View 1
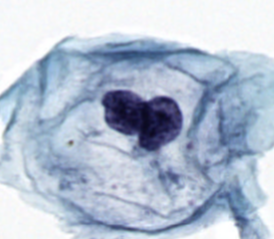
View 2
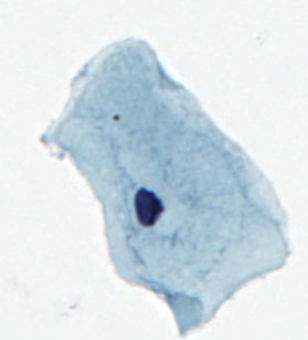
Papanicolaou-stained cervical cytology.
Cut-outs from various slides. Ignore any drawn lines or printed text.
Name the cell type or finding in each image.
View 1: squamous cell(s) with repair
View 2: superficial squamous cell(s)